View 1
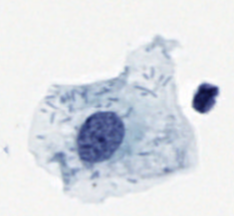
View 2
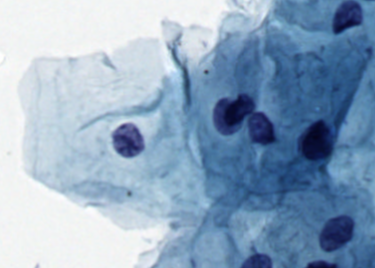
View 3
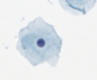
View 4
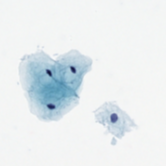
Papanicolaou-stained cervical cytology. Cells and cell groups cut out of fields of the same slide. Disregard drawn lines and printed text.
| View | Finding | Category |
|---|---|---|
| 1 | intermediate squamous cell(s) | normal cellular component |
| 2 | intermediate squamous cell(s) | normal cellular component |
| 3 | intermediate squamous cell(s) | normal cellular component |
| 4 | superficial squamous cell(s) | normal cellular component |